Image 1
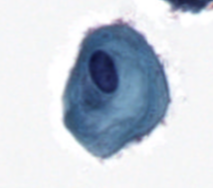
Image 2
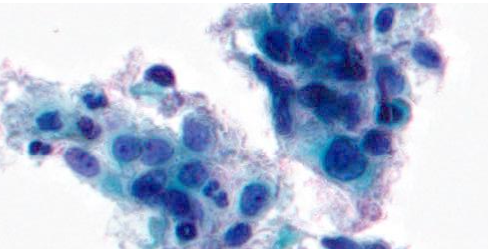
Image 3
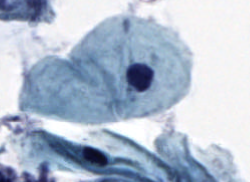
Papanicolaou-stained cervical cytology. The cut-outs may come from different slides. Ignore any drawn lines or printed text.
Image 1: squamous metaplasia
Image 2: HSIL
Image 3: intermediate squamous cell(s)